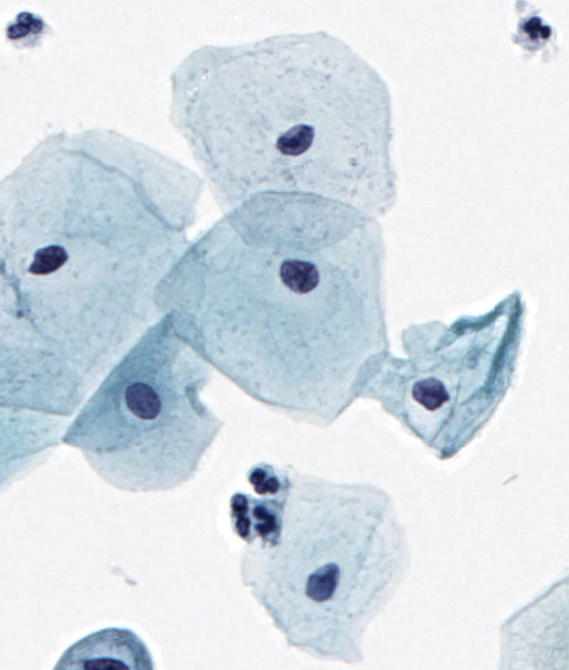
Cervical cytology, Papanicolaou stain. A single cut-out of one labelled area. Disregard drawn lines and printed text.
Intermediate squamous cell(s). Category: normal cellular component.